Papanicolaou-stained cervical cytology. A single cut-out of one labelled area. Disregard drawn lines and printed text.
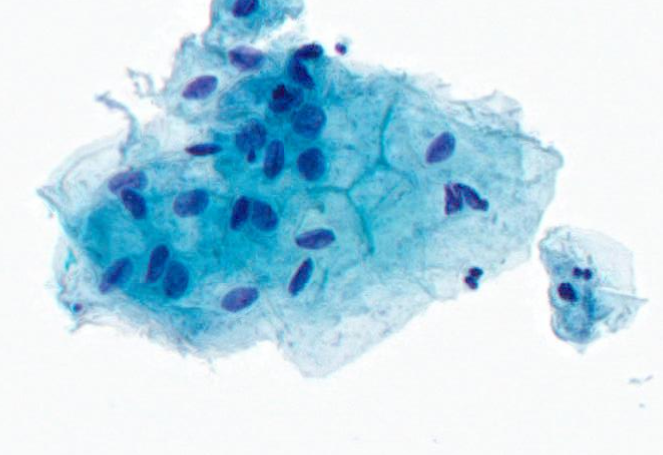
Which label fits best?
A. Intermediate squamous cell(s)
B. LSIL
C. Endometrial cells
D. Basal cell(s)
A. Intermediate squamous cell(s)